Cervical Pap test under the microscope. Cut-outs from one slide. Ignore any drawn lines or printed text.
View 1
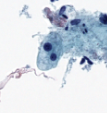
Finding: parabasal cell(s)
Category: normal cellular component
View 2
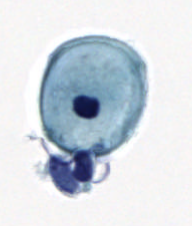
Finding: intermediate squamous cell(s)
Category: normal cellular component